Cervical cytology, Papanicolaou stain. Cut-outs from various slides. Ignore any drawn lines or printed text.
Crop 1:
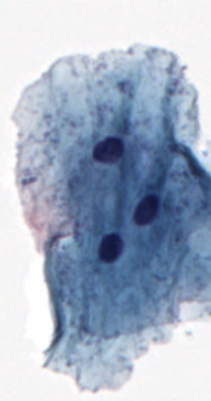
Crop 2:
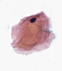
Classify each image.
Crop 1: superficial squamous cell(s)
Crop 2: superficial squamous cell(s)